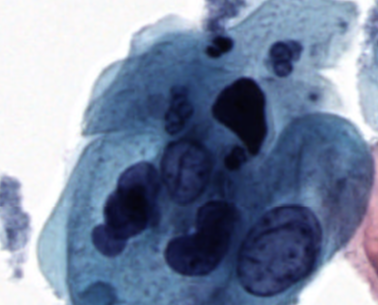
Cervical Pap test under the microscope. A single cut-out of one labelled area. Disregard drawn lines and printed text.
This shows atypical squamous cells, cannot exclude HSIL (ASC-H).